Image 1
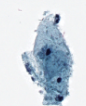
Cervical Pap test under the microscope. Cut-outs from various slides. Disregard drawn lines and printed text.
This shows Gardnerella vaginalis (shift in flora suggestive of bacterial vaginosis).
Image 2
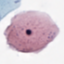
Read as superficial squamous cell(s).
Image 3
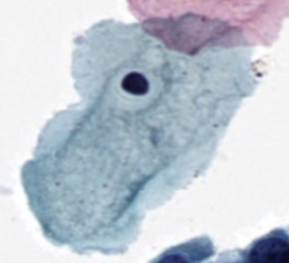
The finding here is superficial squamous cell(s).
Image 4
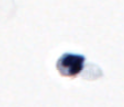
Read as neutrophil(s).
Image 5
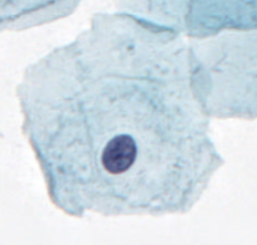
Read as intermediate squamous cell(s).
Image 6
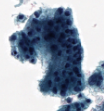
HSIL. Category: epithelial cell abnormality, squamous.
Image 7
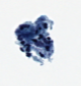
This shows neutrophil(s).
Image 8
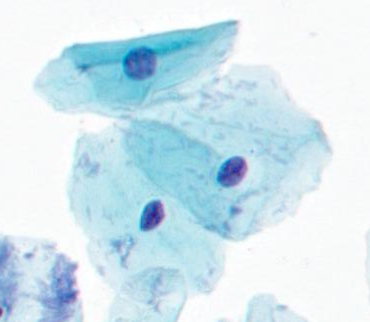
Read as intermediate squamous cell(s).